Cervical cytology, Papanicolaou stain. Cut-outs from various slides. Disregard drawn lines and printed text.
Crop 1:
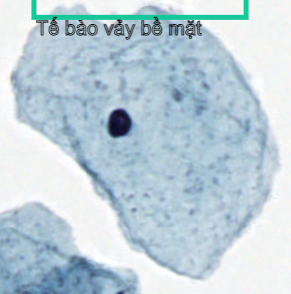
{"finding": "intermediate squamous cell(s)", "category": "normal cellular component"}
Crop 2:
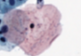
{"finding": "superficial squamous cell(s)", "category": "normal cellular component"}
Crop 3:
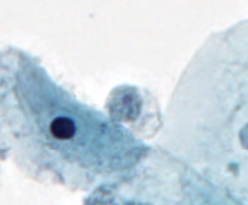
{"finding": "Trichomonas vaginalis", "category": "organism"}
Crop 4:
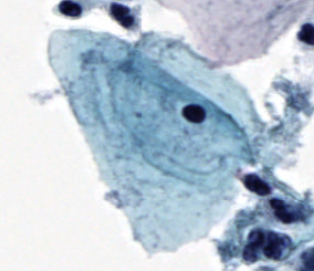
{"finding": "superficial squamous cell(s)", "category": "normal cellular component"}
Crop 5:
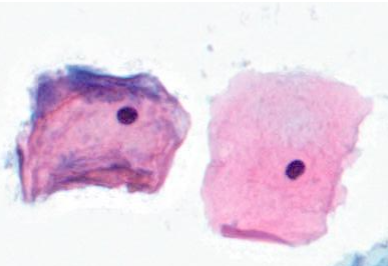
{"finding": "superficial squamous cell(s)", "category": "normal cellular component"}